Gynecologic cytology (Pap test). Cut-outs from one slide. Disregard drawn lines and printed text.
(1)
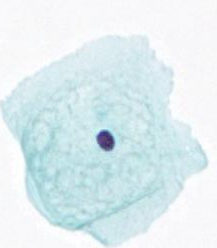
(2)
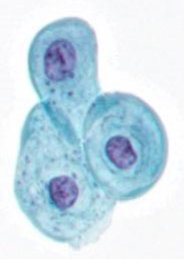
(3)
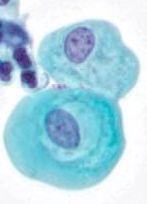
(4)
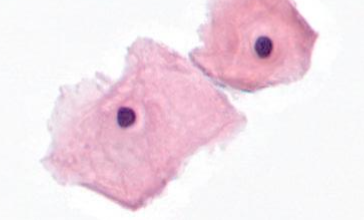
Image 1: superficial squamous cell(s)
Image 2: squamous metaplasia
Image 3: squamous metaplasia
Image 4: superficial squamous cell(s)